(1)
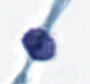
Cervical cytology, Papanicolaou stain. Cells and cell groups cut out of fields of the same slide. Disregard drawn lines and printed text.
Interpretation: lymphocyte(s).
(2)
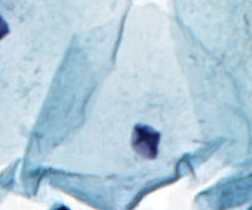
Interpretation: intermediate squamous cell(s).
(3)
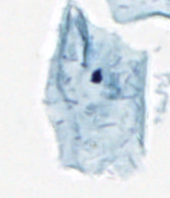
Interpretation: superficial squamous cell(s).
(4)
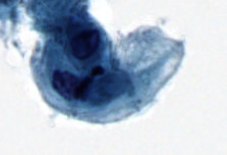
Interpretation: squamous metaplasia.
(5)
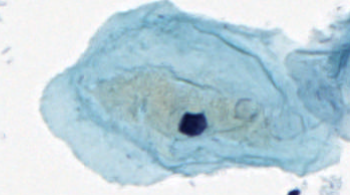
The finding here is superficial squamous cell(s).